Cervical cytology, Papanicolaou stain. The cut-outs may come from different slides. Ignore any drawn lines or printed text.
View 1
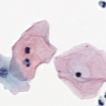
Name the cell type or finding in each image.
This shows superficial squamous cell(s).
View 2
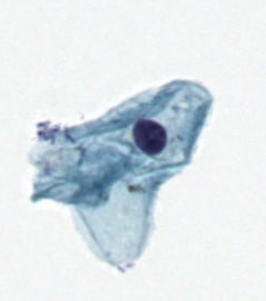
This shows intermediate squamous cell(s).
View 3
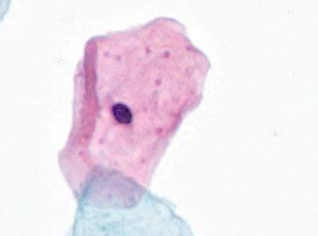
Read as superficial squamous cell(s).
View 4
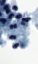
Read as neutrophil(s).
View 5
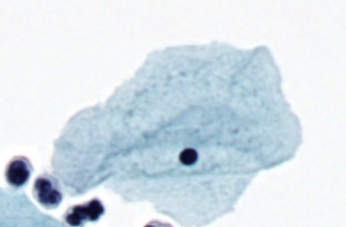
This shows superficial squamous cell(s).
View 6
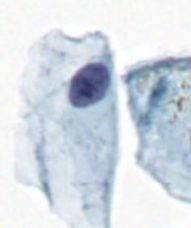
This shows intermediate squamous cell(s).